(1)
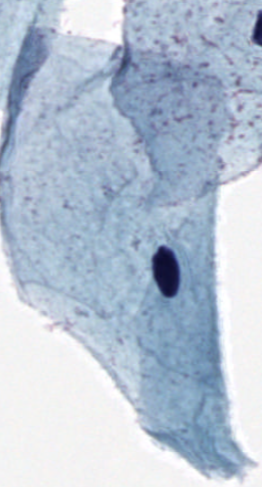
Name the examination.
Papanicolaou-stained cervical cytology.
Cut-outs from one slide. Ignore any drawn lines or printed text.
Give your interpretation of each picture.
Interpretation: superficial squamous cell(s).
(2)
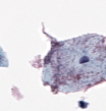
Read as superficial squamous cell(s).
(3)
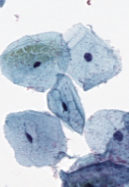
Seen here: intermediate squamous cell(s) (category: normal cellular component).